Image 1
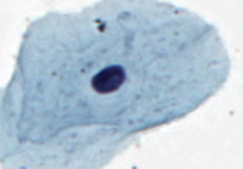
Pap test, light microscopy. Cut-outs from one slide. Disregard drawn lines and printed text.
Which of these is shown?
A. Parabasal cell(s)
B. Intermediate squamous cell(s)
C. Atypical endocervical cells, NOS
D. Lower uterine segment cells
B. Intermediate squamous cell(s)
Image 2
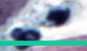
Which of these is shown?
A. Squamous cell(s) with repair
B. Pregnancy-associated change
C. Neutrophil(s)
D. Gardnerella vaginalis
C. Neutrophil(s)
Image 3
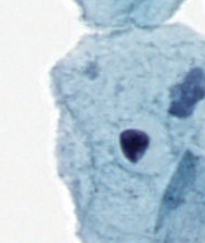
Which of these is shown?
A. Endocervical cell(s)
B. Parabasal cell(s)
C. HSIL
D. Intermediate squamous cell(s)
D. Intermediate squamous cell(s)